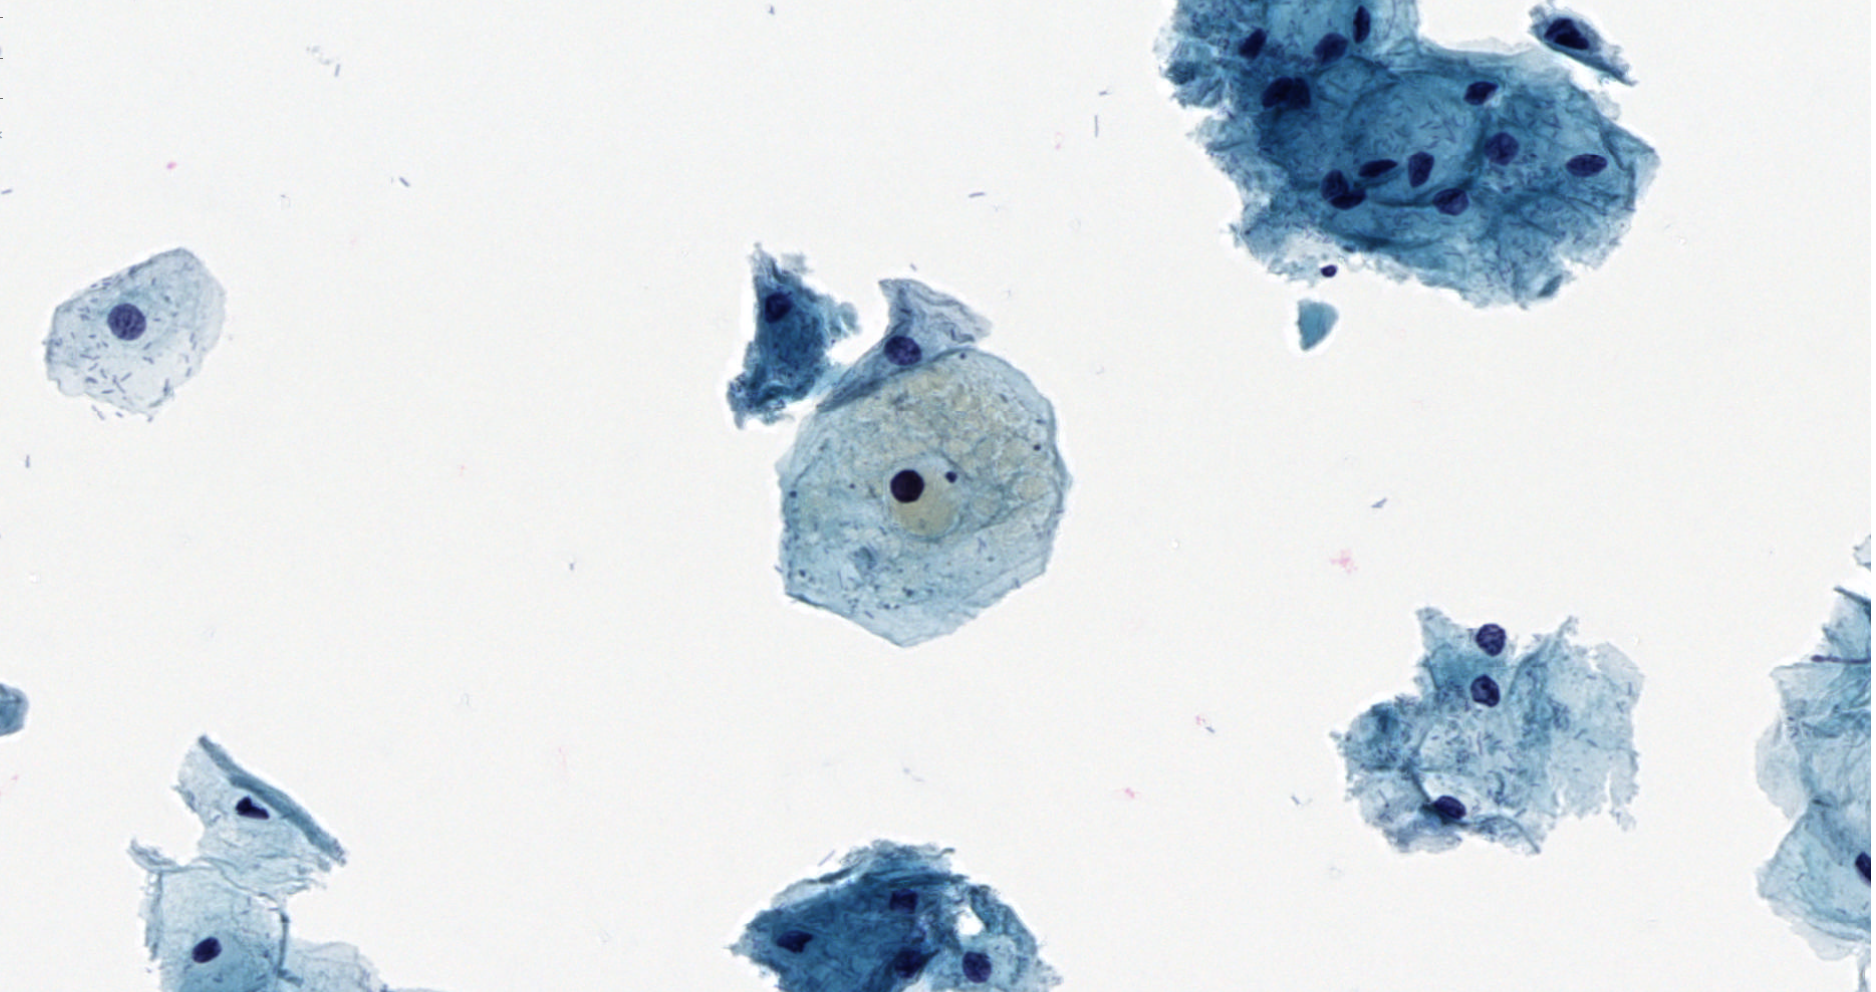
Gynecologic cytology (Pap test).
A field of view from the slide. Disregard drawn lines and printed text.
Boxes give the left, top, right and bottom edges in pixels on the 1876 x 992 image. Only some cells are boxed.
Superficial squamous cell(s) at left=750, top=296, right=1132, bottom=672